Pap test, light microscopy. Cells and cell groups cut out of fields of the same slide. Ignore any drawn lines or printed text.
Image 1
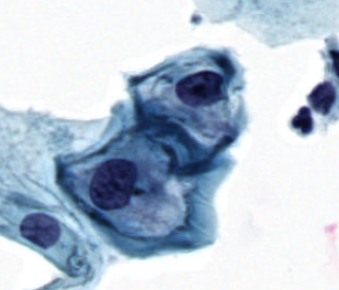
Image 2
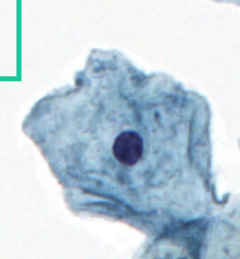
Image 1: low-grade squamous intraepithelial lesion (LSIL)
Image 2: intermediate squamous cell(s)